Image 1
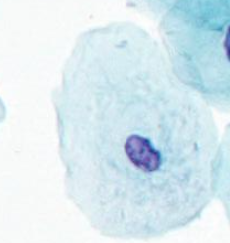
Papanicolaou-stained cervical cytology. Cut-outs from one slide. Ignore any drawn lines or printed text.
Read as superficial squamous cell(s).
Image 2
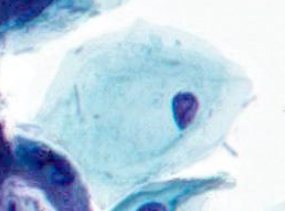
Read as superficial squamous cell(s).
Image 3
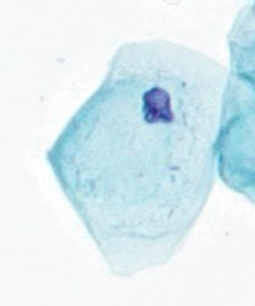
Read as superficial squamous cell(s).